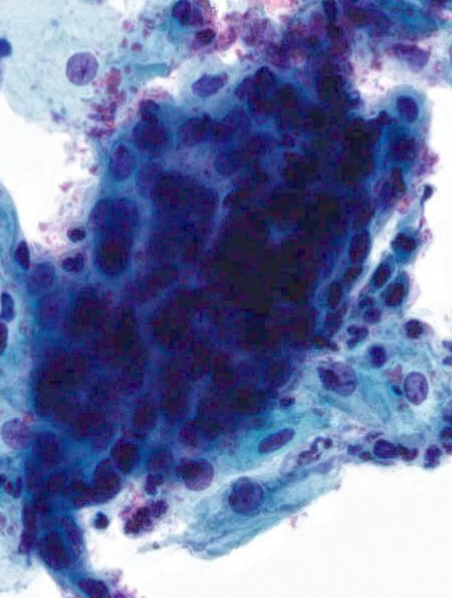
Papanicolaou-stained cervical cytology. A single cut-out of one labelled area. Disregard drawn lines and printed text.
This shows parabasal cell(s).